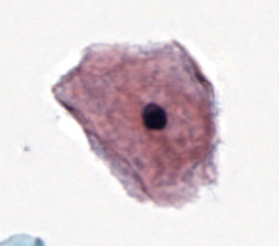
Cervical cytology, Papanicolaou stain.
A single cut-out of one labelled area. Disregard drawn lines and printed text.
Read as shift in flora suggestive of bacterial vaginosis.